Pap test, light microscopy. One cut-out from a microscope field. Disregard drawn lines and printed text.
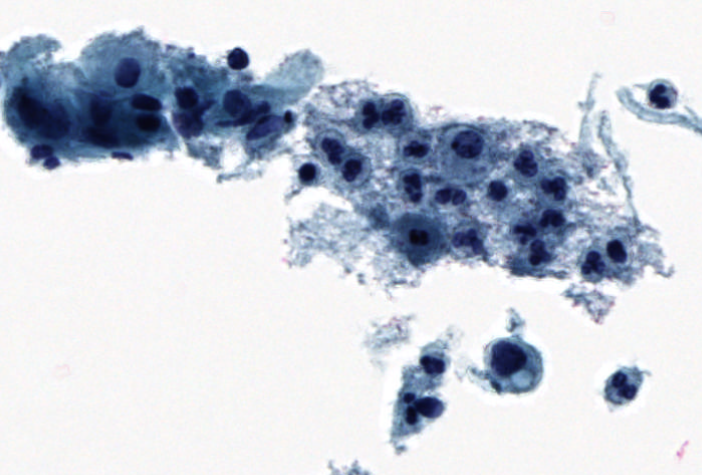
Finding: parabasal cell(s)
Category: normal cellular component